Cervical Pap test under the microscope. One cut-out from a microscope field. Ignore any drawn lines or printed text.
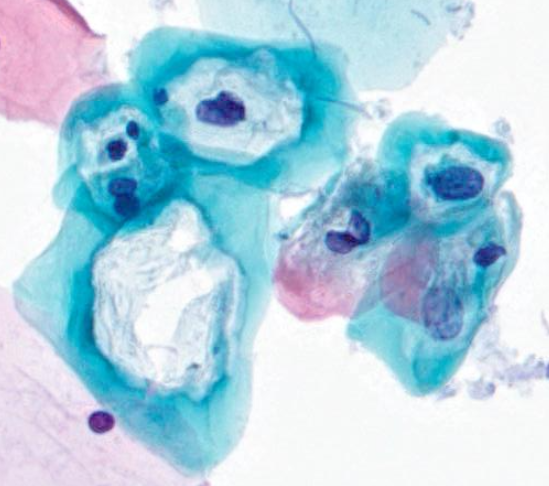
Read as LSIL.